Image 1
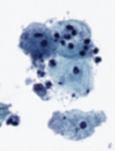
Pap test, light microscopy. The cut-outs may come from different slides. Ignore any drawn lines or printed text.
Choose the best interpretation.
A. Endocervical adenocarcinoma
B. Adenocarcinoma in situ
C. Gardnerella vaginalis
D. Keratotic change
C. Gardnerella vaginalis
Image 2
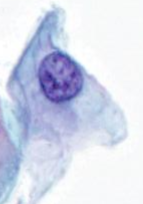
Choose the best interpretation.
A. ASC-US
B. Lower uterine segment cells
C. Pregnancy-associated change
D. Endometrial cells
A. ASC-US